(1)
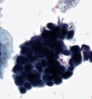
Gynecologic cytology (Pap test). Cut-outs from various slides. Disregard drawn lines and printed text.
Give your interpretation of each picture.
This shows atypical glandular cells, NOS.
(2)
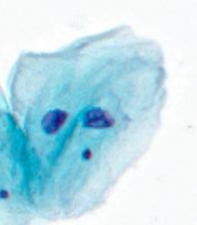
This shows intermediate squamous cell(s).
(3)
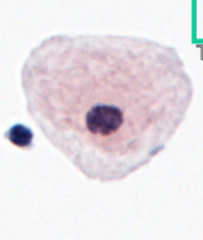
This shows intermediate squamous cell(s).
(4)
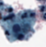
Interpretation: parabasal cell(s).
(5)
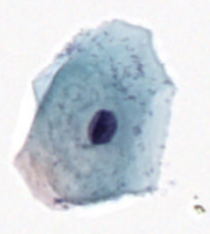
Interpretation: superficial squamous cell(s).
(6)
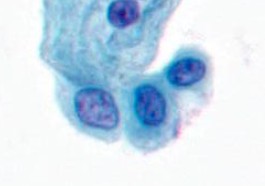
Interpretation: squamous metaplasia.